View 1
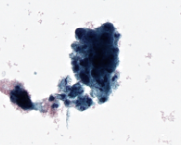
Gynecologic cytology (Pap test).
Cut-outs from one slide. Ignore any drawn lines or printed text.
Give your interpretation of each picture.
This shows HSIL.
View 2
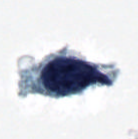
Read as HSIL.
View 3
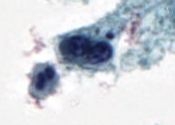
HSIL.
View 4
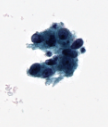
Seen here: HSIL (category: epithelial cell abnormality, squamous).
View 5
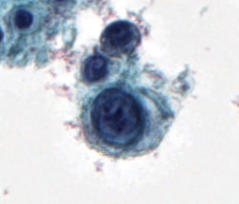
The finding here is HSIL.
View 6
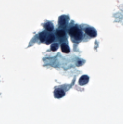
Read as HSIL.
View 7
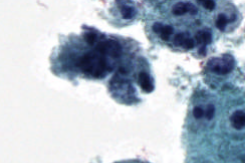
Read as ASC-H.
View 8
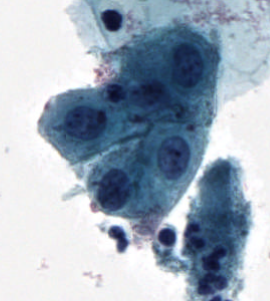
This shows low-grade squamous intraepithelial lesion (LSIL).